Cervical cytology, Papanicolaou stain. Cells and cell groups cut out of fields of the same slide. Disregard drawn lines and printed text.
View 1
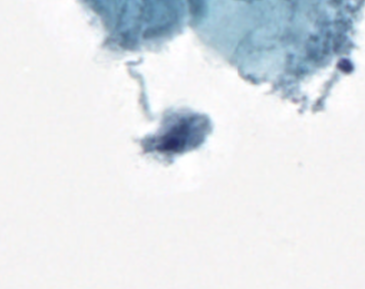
{"finding": "Trichomonas vaginalis", "category": "organism"}
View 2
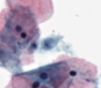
{"finding": "Candida spp.", "category": "organism"}
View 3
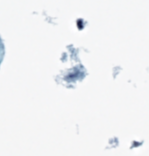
{"finding": "Trichomonas vaginalis", "category": "organism"}